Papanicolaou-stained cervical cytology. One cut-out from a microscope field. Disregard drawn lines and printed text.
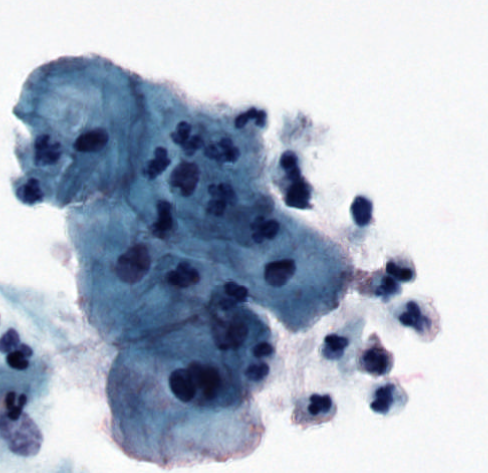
Finding: intermediate squamous cell(s)
Category: normal cellular component